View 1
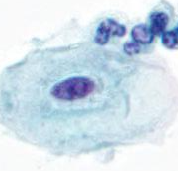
Papanicolaou-stained cervical cytology.
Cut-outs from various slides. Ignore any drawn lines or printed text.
The finding here is intermediate squamous cell(s).
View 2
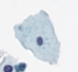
Read as intermediate squamous cell(s).
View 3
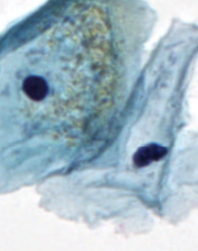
The finding here is superficial squamous cell(s).
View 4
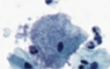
Read as shift in flora suggestive of bacterial vaginosis.
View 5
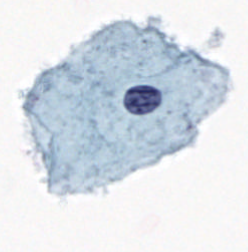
The finding here is intermediate squamous cell(s).
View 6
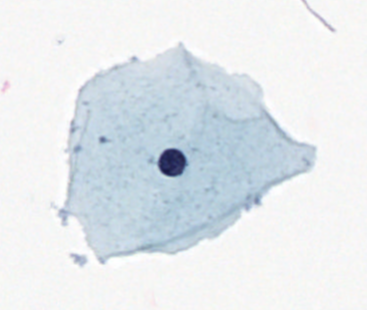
The finding here is intermediate squamous cell(s).
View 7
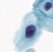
Interpretation: atypical squamous cells of undetermined significance (ASC-US).
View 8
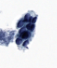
The finding here is high-grade squamous intraepithelial lesion (HSIL).